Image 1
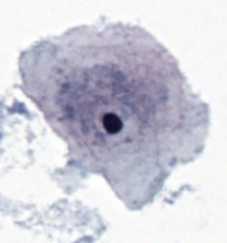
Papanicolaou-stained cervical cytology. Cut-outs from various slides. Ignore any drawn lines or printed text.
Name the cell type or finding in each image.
This shows superficial squamous cell(s).
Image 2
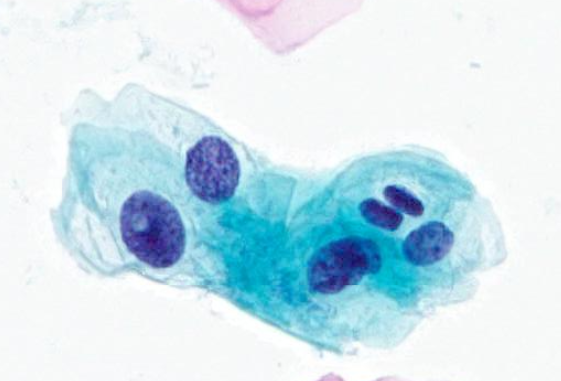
The finding here is low-grade squamous intraepithelial lesion (LSIL).
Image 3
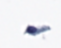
Seen here: endocervical glandular cell(s) (category: normal cellular component).